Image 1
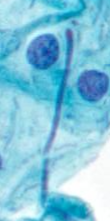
Cervical Pap test under the microscope.
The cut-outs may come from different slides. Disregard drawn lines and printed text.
{"finding": "Candida spp.", "category": "organism"}
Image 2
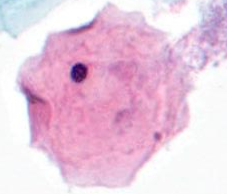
{"finding": "superficial squamous cell(s)", "category": "normal cellular component"}
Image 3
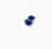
{"finding": "neutrophil(s)"}
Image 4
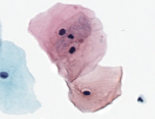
{"finding": "superficial squamous cell(s)", "category": "normal cellular component"}
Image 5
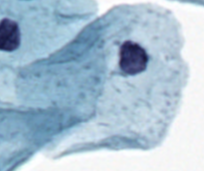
{"finding": "intermediate squamous cell(s)", "category": "normal cellular component"}